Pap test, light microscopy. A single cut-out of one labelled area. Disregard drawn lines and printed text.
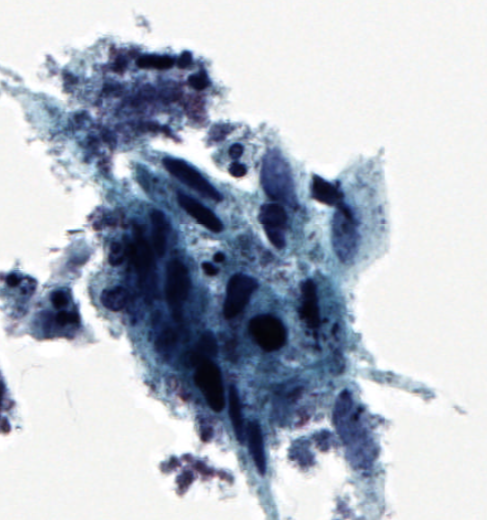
{"finding": "squamous cell carcinoma", "category": "epithelial cell abnormality, squamous"}